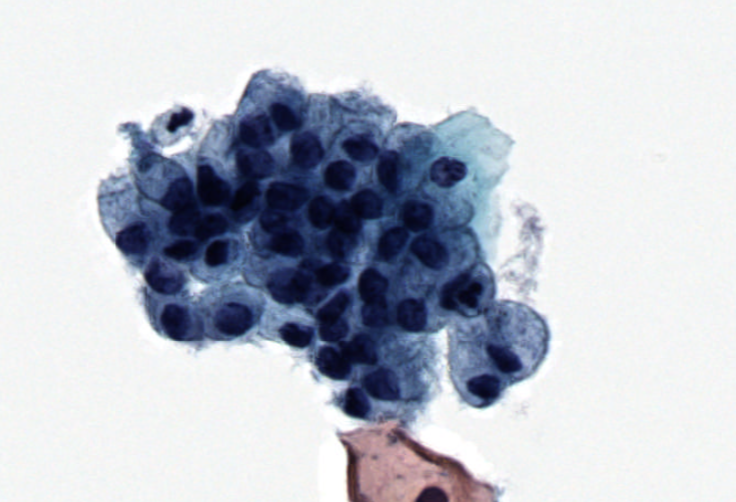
Pap test, light microscopy.
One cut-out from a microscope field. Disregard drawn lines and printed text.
Finding: endocervical cell(s)
Category: normal cellular component